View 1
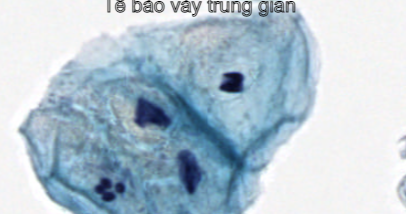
Gynecologic cytology (Pap test).
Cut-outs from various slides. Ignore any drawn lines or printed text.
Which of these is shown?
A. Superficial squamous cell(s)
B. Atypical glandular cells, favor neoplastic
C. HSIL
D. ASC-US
A. Superficial squamous cell(s)
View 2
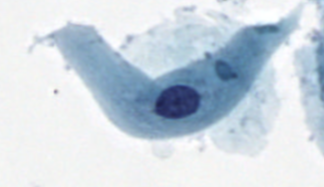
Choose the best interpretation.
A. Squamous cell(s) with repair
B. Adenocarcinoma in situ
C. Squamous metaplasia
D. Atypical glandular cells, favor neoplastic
C. Squamous metaplasia
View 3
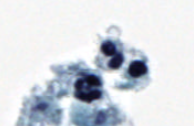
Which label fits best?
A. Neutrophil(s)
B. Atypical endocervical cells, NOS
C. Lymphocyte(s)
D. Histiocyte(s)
A. Neutrophil(s)